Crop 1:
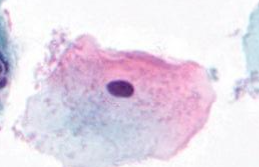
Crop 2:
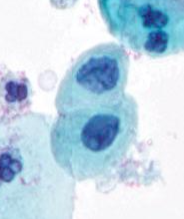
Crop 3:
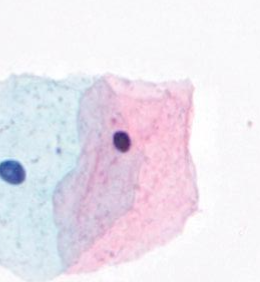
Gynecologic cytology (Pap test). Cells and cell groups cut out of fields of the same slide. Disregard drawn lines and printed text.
{"crop_1": "superficial squamous cell(s)", "crop_2": "HSV-infected cell(s)", "crop_3": "superficial squamous cell(s)"}